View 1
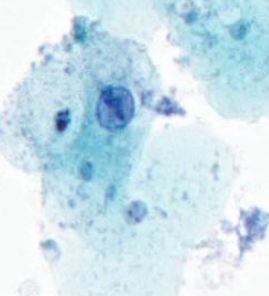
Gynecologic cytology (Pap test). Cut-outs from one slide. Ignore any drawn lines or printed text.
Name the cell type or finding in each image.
Atypical squamous cells of undetermined significance (ASC-US). Category: epithelial cell abnormality, squamous.
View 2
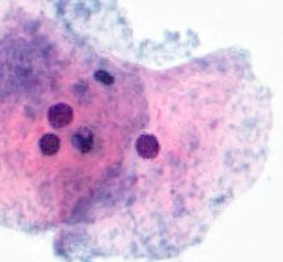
Shift in flora suggestive of bacterial vaginosis. Category: organism.
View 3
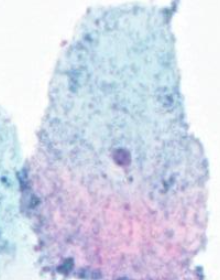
Shift in flora suggestive of bacterial vaginosis. Category: organism.
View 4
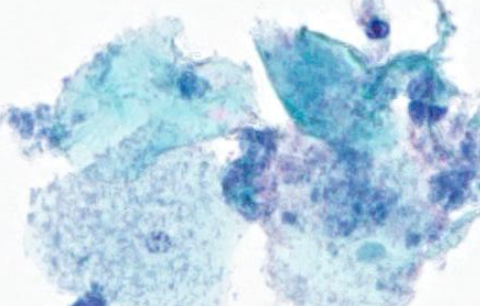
This shows shift in flora suggestive of bacterial vaginosis.
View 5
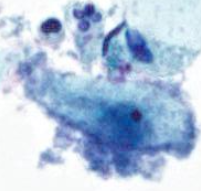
Shift in flora suggestive of bacterial vaginosis. Category: organism.